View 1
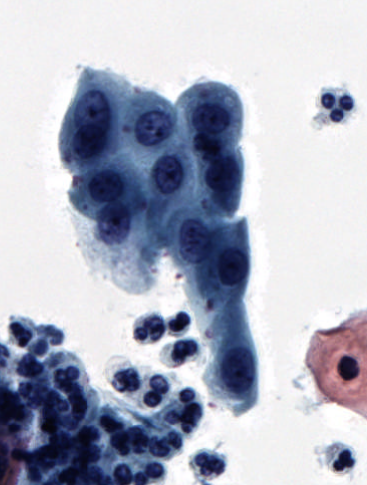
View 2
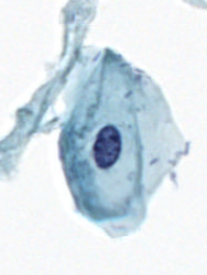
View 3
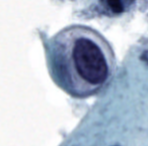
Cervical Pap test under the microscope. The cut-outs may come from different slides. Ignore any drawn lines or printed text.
View 1: parabasal cell(s)
View 2: intermediate squamous cell(s)
View 3: atypical squamous cells, cannot exclude HSIL (ASC-H)